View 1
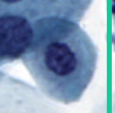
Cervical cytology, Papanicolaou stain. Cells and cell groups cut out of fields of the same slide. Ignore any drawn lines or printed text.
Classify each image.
Interpretation: parabasal cell(s).
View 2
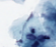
Fungal organisms morphologically consistent with Candida spp.
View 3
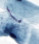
The finding here is fungal organisms morphologically consistent with Candida spp.
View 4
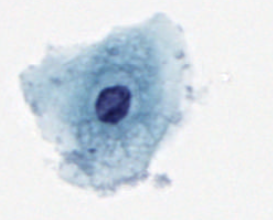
Intermediate squamous cell(s).